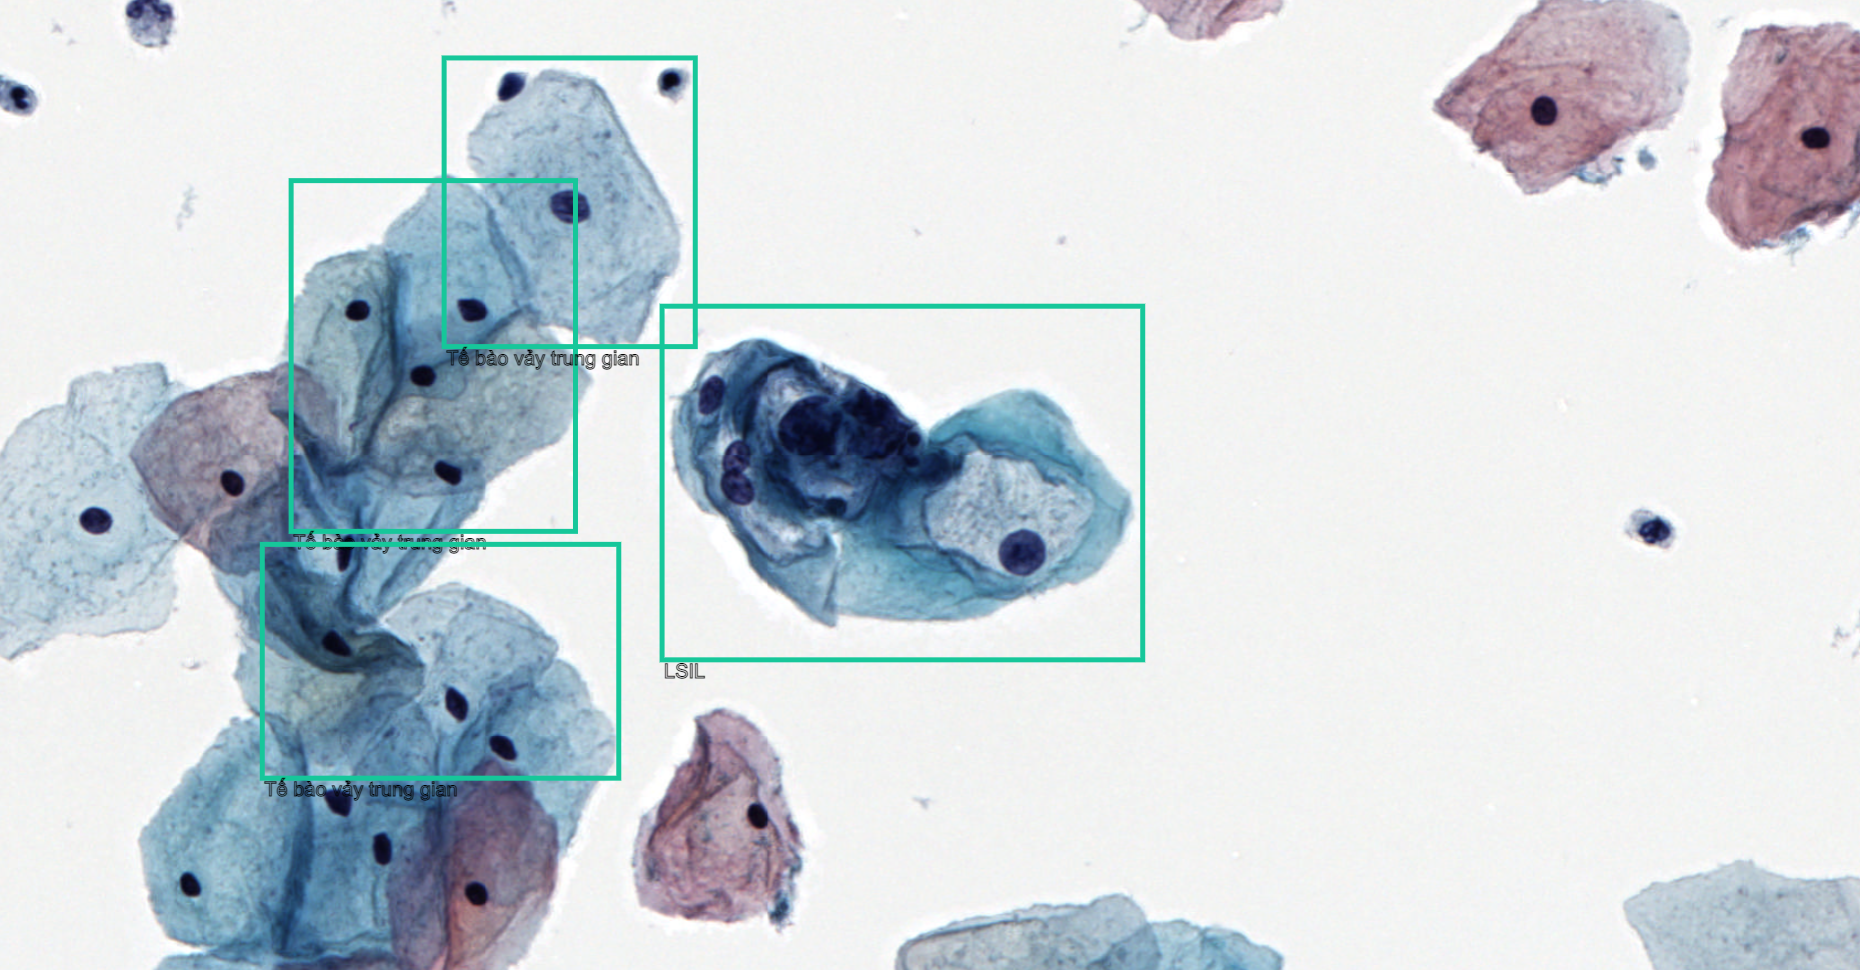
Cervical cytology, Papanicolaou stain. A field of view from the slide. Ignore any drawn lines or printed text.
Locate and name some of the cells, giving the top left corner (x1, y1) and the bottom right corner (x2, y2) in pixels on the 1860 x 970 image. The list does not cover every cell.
Intermediate squamous cell(s) at x1=262, y1=544, x2=619, y2=778
Intermediate squamous cell(s) at x1=444, y1=58, x2=695, y2=347
Superficial squamous cell(s) at x1=610, y1=703, x2=860, y2=934
Low-grade squamous intraepithelial lesion (LSIL) at x1=662, y1=306, x2=1143, y2=660
Superficial squamous cell(s) at x1=1443, y1=5, x2=1690, y2=208
Superficial squamous cell(s) at x1=1710, y1=9, x2=1860, y2=292